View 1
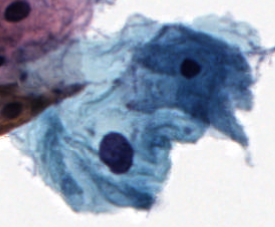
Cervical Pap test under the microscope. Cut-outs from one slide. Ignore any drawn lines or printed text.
Intermediate squamous cell(s). Category: normal cellular component.
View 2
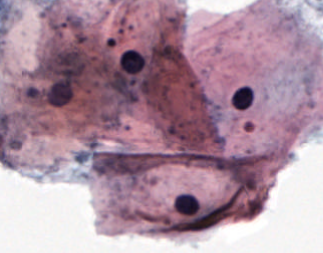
Superficial squamous cell(s).
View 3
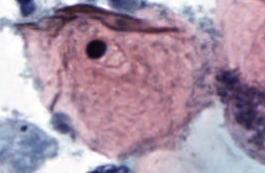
Seen here: superficial squamous cell(s) (category: normal cellular component).
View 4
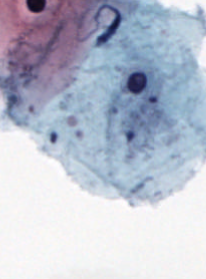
This shows superficial squamous cell(s).
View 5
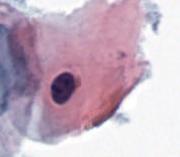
Superficial squamous cell(s). Category: normal cellular component.
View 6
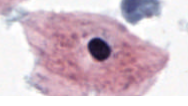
Superficial squamous cell(s).
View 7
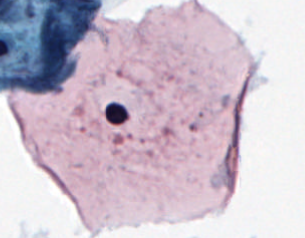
Superficial squamous cell(s). Category: normal cellular component.
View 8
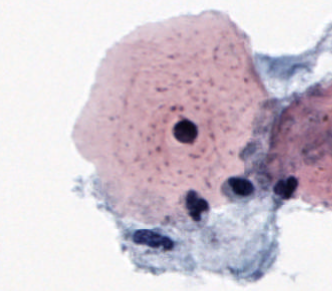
Superficial squamous cell(s).